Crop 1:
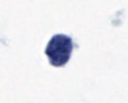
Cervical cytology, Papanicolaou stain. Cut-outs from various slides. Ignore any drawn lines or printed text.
Lymphocyte(s).
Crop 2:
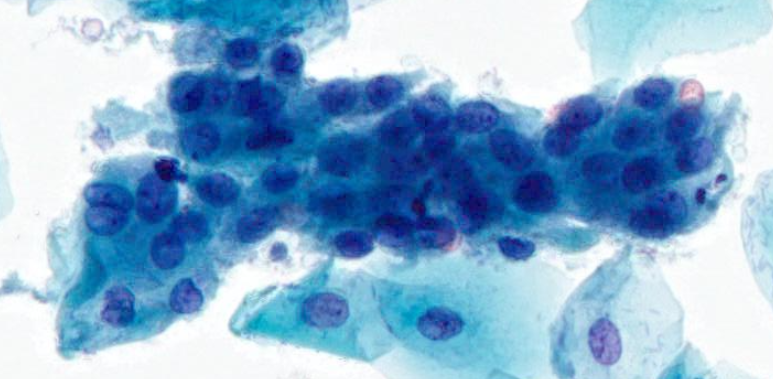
Seen here: squamous metaplasia (category: non-neoplastic finding).
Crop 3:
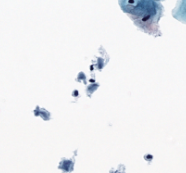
Seen here: Trichomonas vaginalis (category: organism).
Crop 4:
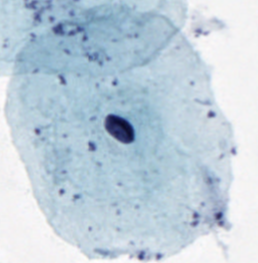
Intermediate squamous cell(s).
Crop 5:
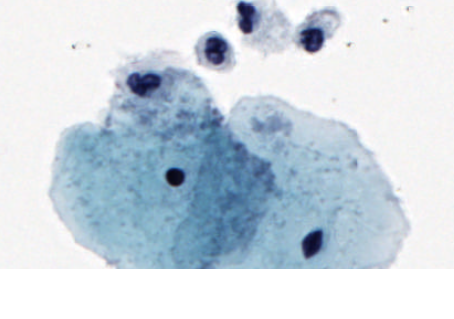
The finding here is superficial squamous cell(s).